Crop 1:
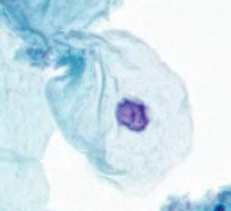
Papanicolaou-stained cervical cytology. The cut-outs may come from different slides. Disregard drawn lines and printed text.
{"finding": "superficial squamous cell(s)", "category": "normal cellular component"}
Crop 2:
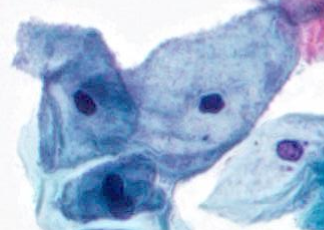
{"finding": "Gardnerella vaginalis", "category": "organism"}
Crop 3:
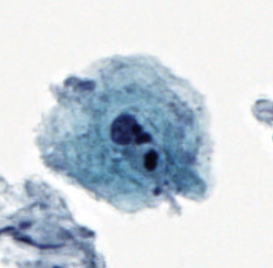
{"finding": "intermediate squamous cell(s)", "category": "normal cellular component"}
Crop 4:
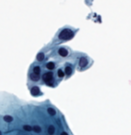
{"finding": "ASC-H", "category": "epithelial cell abnormality, squamous"}
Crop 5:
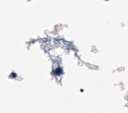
{"finding": "Candida spp.", "category": "organism"}
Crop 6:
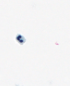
{"finding": "neutrophil(s)"}
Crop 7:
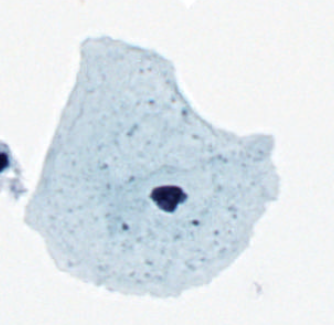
{"finding": "superficial squamous cell(s)", "category": "normal cellular component"}
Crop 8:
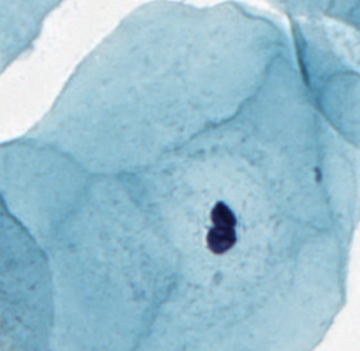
{"finding": "superficial squamous cell(s)", "category": "normal cellular component"}